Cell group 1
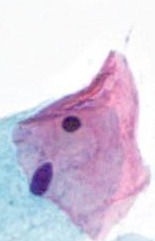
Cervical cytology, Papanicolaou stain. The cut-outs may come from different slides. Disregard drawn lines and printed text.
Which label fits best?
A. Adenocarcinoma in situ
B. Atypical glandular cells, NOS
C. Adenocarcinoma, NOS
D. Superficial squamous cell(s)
D. Superficial squamous cell(s)
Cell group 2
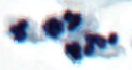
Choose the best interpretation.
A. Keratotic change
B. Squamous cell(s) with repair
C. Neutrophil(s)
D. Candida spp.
C. Neutrophil(s)
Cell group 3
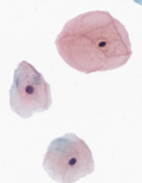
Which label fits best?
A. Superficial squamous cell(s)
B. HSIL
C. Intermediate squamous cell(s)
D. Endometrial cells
A. Superficial squamous cell(s)